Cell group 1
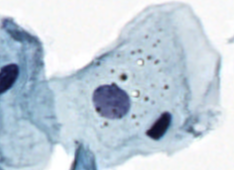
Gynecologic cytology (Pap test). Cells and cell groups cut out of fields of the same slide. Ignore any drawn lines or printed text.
Intermediate squamous cell(s).
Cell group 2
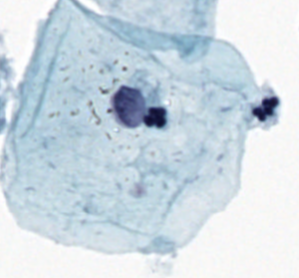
This shows superficial squamous cell(s).
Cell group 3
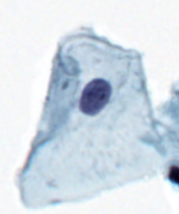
Intermediate squamous cell(s).
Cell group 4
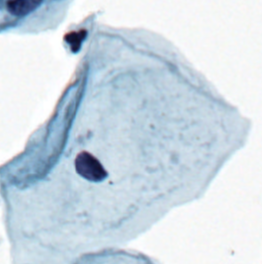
Superficial squamous cell(s). Category: normal cellular component.